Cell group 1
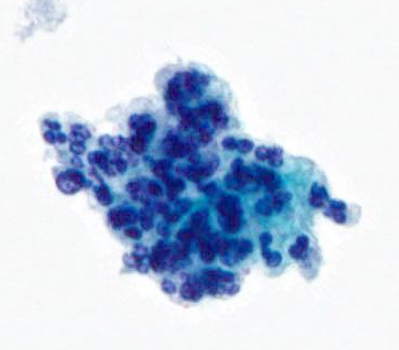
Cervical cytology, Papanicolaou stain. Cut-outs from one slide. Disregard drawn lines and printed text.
Interpretation: polymorphonuclear neutrophil(s).
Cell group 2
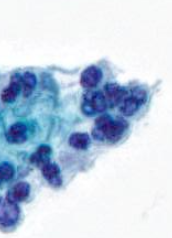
Polymorphonuclear neutrophil(s).